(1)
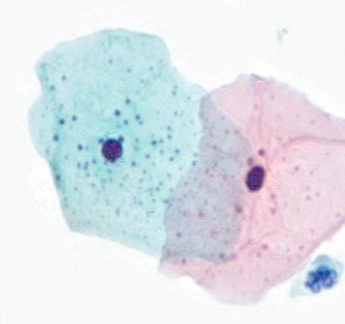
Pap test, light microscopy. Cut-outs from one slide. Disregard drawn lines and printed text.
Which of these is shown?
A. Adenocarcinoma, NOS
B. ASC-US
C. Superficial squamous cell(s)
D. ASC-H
C. Superficial squamous cell(s)
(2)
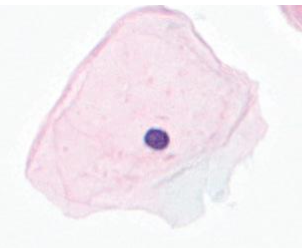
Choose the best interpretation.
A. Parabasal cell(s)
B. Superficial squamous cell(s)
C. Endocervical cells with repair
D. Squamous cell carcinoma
B. Superficial squamous cell(s)